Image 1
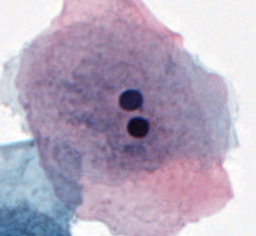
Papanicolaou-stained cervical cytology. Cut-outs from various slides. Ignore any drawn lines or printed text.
Superficial squamous cell(s).
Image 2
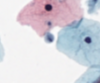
Seen here: Trichomonas vaginalis (category: organism).
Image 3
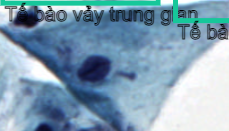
Read as intermediate squamous cell(s).
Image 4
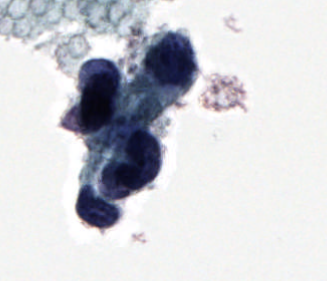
High-grade squamous intraepithelial lesion (HSIL).
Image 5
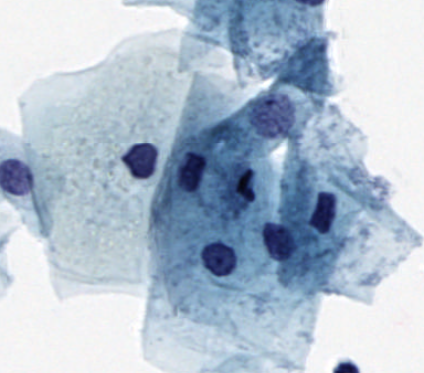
Seen here: intermediate squamous cell(s) (category: normal cellular component).